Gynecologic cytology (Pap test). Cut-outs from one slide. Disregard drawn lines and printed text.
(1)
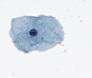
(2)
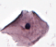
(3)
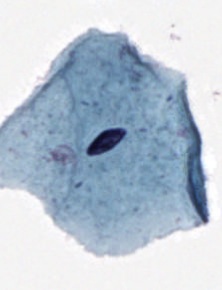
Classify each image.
Image 1: intermediate squamous cell(s)
Image 2: superficial squamous cell(s)
Image 3: intermediate squamous cell(s)